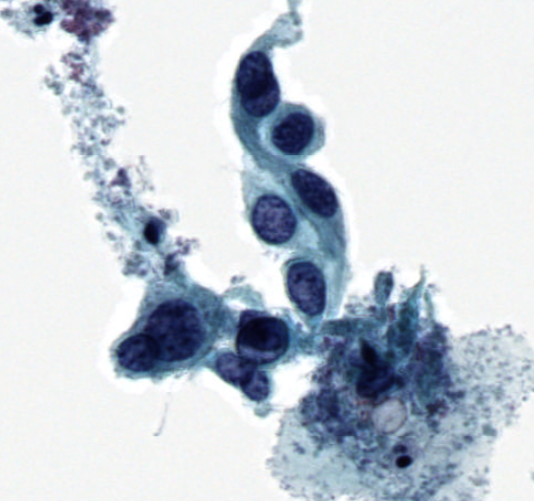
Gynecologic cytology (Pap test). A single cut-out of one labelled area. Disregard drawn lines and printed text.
The finding here is squamous cell carcinoma (SCC).